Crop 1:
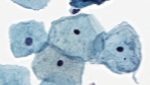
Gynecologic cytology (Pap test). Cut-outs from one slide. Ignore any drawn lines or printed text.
The finding here is intermediate squamous cell(s).
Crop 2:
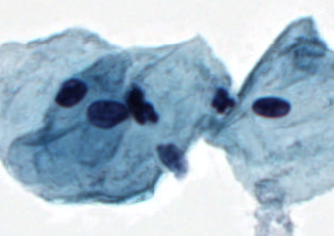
Seen here: intermediate squamous cell(s) (category: normal cellular component).
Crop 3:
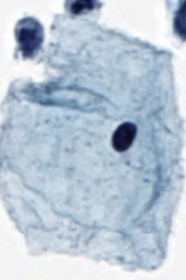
Intermediate squamous cell(s). Category: normal cellular component.
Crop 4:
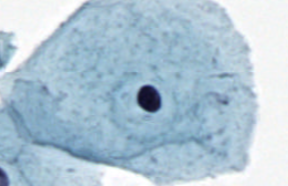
Interpretation: intermediate squamous cell(s).
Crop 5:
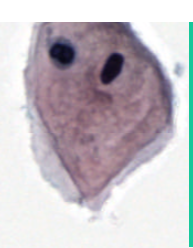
Read as superficial squamous cell(s).